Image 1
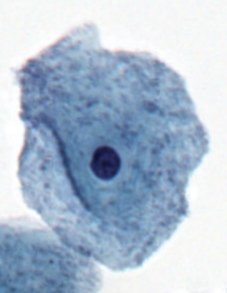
Cervical Pap test under the microscope.
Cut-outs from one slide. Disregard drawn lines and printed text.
Read as intermediate squamous cell(s).
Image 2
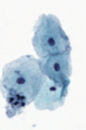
Interpretation: intermediate squamous cell(s).